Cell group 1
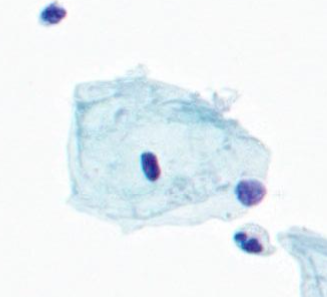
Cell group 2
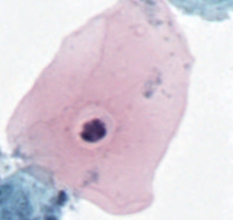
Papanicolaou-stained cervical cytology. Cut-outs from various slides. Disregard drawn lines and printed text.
Cell group 1: superficial squamous cell(s)
Cell group 2: superficial squamous cell(s)